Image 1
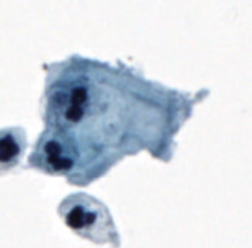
Papanicolaou-stained cervical cytology.
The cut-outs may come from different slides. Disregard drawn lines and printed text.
Finding: superficial squamous cell(s)
Category: normal cellular component
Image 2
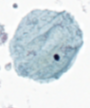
Finding: superficial squamous cell(s)
Category: normal cellular component
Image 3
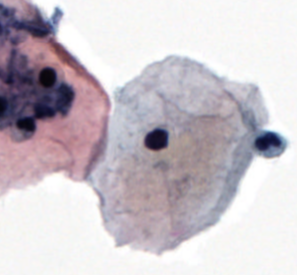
Finding: superficial squamous cell(s)
Category: normal cellular component